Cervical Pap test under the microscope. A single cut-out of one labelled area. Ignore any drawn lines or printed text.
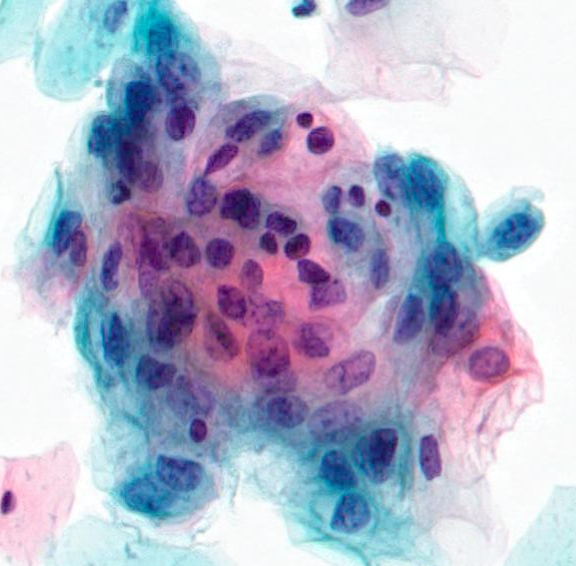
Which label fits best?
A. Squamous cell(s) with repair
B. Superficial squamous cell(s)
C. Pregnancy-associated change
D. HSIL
D. HSIL